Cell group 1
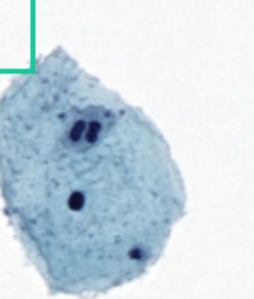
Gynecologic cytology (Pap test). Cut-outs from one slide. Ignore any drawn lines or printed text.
{"finding": "superficial squamous cell(s)", "category": "normal cellular component"}
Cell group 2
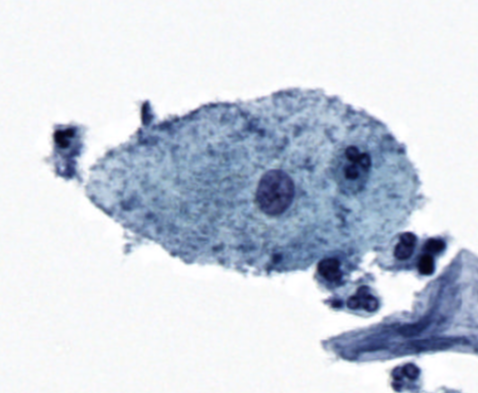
{"finding": "Gardnerella vaginalis", "category": "organism"}
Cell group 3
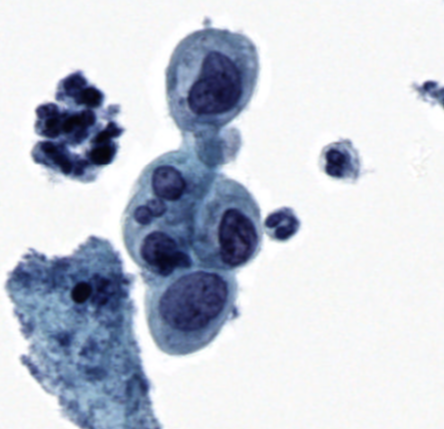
{"finding": "HSIL", "category": "epithelial cell abnormality, squamous"}
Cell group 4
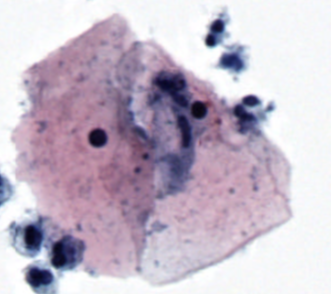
{"finding": "superficial squamous cell(s)", "category": "normal cellular component"}